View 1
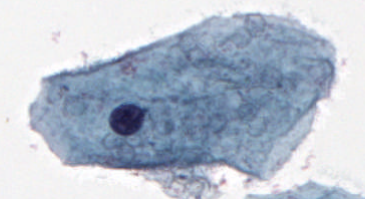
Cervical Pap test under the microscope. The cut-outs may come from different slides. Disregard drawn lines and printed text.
Intermediate squamous cell(s).
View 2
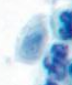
Trichomonas vaginalis. Category: organism.
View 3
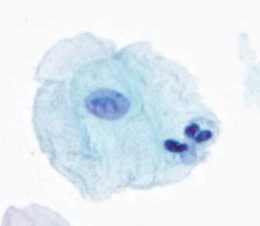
Seen here: intermediate squamous cell(s) (category: normal cellular component).
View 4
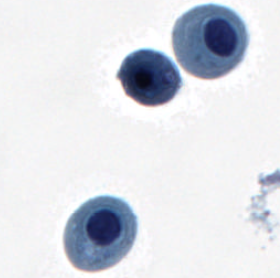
Parabasal cell(s).
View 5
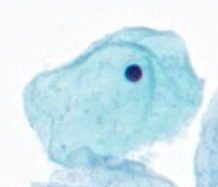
Interpretation: superficial squamous cell(s).
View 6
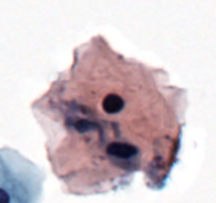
Superficial squamous cell(s).